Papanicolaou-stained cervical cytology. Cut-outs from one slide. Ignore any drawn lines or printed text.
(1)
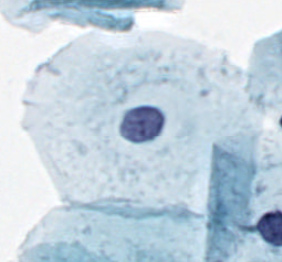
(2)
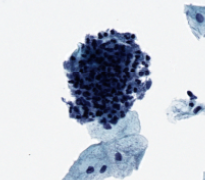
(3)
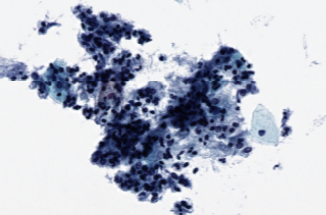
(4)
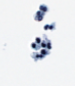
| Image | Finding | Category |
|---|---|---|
| 1 | intermediate squamous cell(s) | normal cellular component |
| 2 | polymorphonuclear neutrophil(s) | - |
| 3 | polymorphonuclear neutrophil(s) | - |
| 4 | polymorphonuclear neutrophil(s) | - |